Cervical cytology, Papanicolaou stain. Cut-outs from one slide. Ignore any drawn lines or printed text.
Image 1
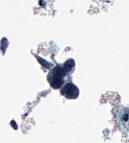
This shows HSIL.
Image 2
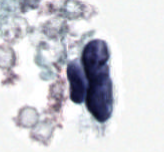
HSIL.